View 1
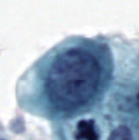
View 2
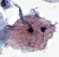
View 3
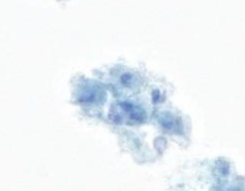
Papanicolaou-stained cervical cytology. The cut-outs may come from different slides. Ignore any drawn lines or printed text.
View 1: basal cell(s)
View 2: superficial squamous cell(s)
View 3: Trichomonas vaginalis